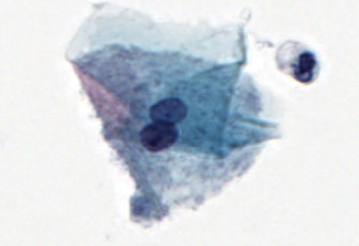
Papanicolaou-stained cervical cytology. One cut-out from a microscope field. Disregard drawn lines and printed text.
Finding: Gardnerella vaginalis (shift in flora suggestive of bacterial vaginosis)
Category: organism